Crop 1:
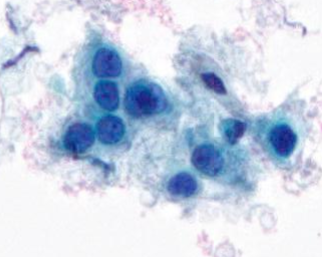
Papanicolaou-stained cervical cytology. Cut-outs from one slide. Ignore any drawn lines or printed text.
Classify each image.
Interpretation: high-grade squamous intraepithelial lesion (HSIL).
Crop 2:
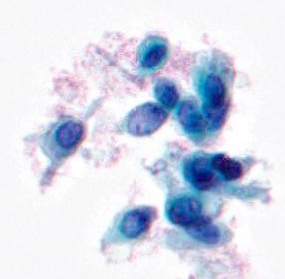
Interpretation: high-grade squamous intraepithelial lesion (HSIL).
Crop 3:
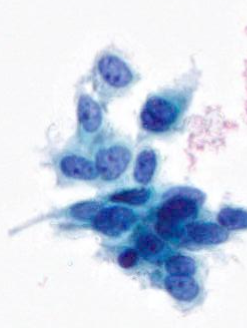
High-grade squamous intraepithelial lesion (HSIL). Category: epithelial cell abnormality, squamous.
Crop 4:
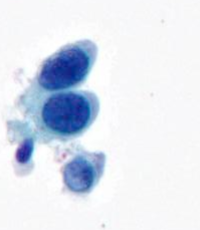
High-grade squamous intraepithelial lesion (HSIL).
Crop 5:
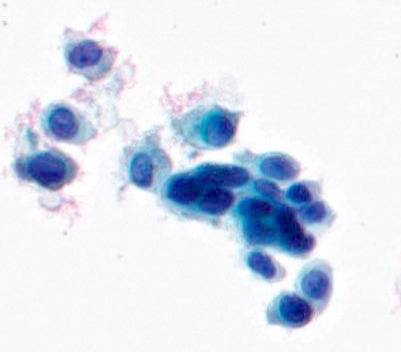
This shows high-grade squamous intraepithelial lesion (HSIL).
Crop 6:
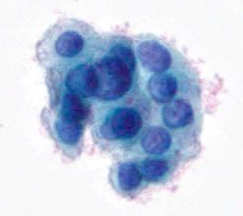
High-grade squamous intraepithelial lesion (HSIL).